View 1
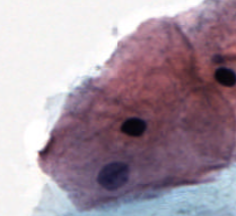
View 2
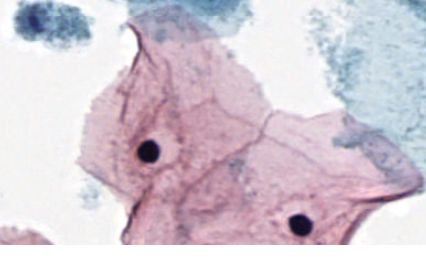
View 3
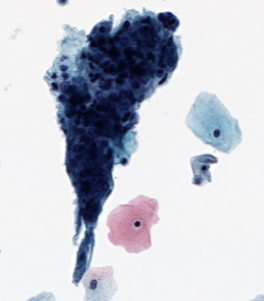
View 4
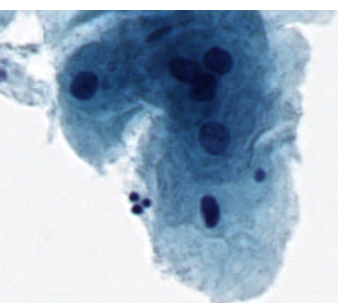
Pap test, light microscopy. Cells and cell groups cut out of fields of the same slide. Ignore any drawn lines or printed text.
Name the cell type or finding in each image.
View 1: superficial squamous cell(s)
View 2: superficial squamous cell(s)
View 3: Gardnerella vaginalis
View 4: Gardnerella vaginalis